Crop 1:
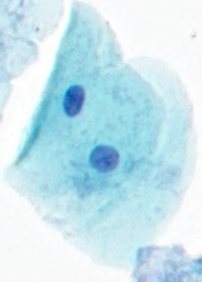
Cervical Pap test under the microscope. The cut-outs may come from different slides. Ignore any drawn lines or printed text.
Interpretation: intermediate squamous cell(s).
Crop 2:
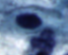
Read as ASC-H.
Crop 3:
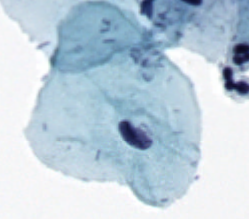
Read as superficial squamous cell(s).
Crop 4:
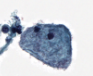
Gardnerella vaginalis. Category: organism.
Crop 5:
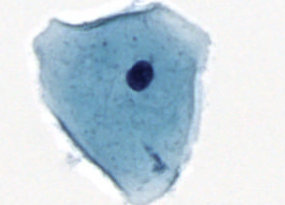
This shows superficial squamous cell(s).